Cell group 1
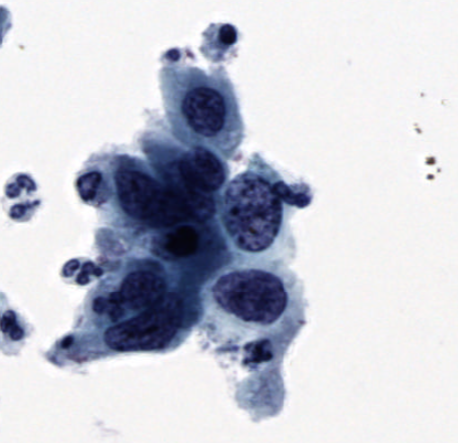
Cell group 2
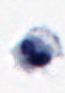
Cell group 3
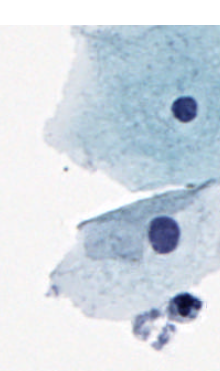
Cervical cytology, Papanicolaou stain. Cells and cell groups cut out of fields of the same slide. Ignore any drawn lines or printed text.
Cell group 1: ASC-H
Cell group 2: neutrophil(s)
Cell group 3: intermediate squamous cell(s)